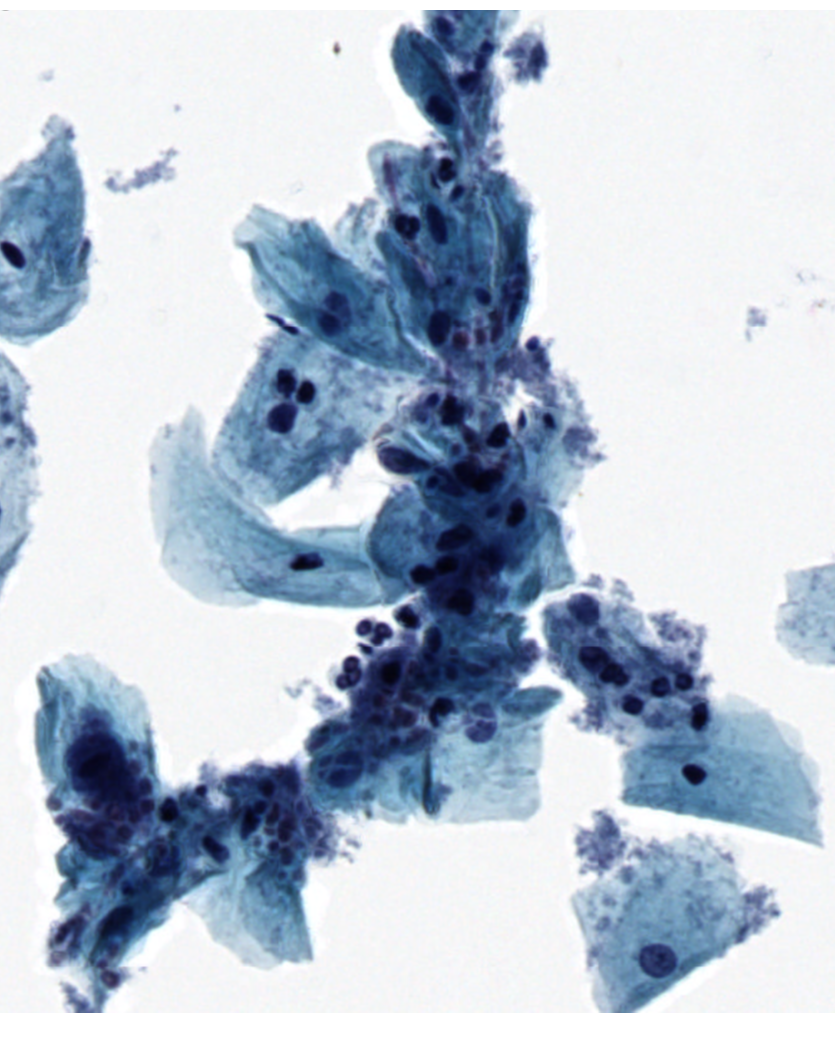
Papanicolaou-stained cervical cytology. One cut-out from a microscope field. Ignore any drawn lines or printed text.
Seen here: fungal organisms morphologically consistent with Candida spp. (category: organism).